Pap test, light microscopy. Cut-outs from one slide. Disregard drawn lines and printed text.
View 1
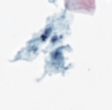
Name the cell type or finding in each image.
Interpretation: Trichomonas vaginalis.
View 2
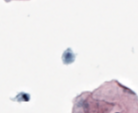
The finding here is Trichomonas vaginalis.
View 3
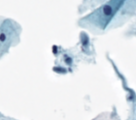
Interpretation: Trichomonas vaginalis.
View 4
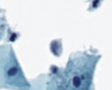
The finding here is Trichomonas vaginalis.
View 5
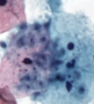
Trichomonas vaginalis. Category: organism.
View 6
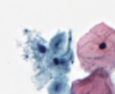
The finding here is Trichomonas vaginalis.
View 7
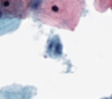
Seen here: Trichomonas vaginalis (category: organism).
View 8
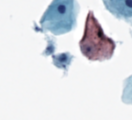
Read as Trichomonas vaginalis.